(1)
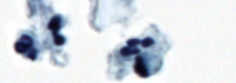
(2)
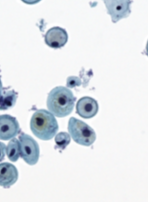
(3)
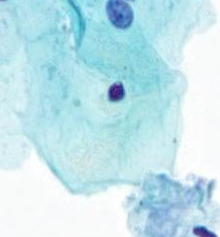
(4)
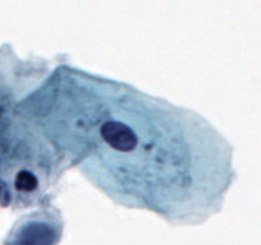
Cervical cytology, Papanicolaou stain.
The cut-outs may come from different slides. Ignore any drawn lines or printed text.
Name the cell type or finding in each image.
Image 1: polymorphonuclear neutrophil(s)
Image 2: parabasal cell(s)
Image 3: intermediate squamous cell(s)
Image 4: intermediate squamous cell(s)